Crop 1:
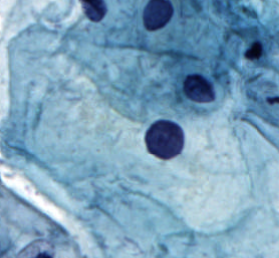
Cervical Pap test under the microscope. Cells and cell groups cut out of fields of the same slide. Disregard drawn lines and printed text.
{"finding": "intermediate squamous cell(s)", "category": "normal cellular component"}
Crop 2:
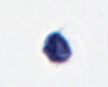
{"finding": "lymphocyte(s)"}
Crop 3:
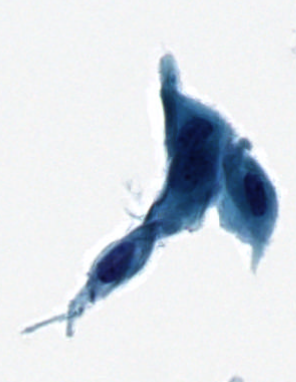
{"finding": "squamous metaplasia", "category": "non-neoplastic finding"}
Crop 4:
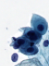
{"finding": "squamous metaplasia", "category": "non-neoplastic finding"}
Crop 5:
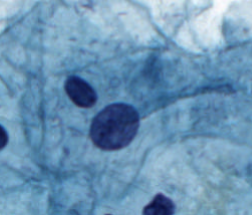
{"finding": "intermediate squamous cell(s)", "category": "normal cellular component"}
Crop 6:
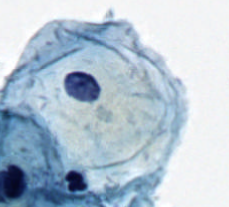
{"finding": "intermediate squamous cell(s)", "category": "normal cellular component"}
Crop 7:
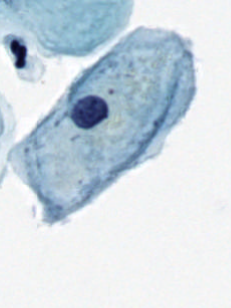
{"finding": "intermediate squamous cell(s)", "category": "normal cellular component"}
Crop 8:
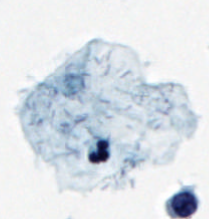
{"finding": "intermediate squamous cell(s)", "category": "normal cellular component"}